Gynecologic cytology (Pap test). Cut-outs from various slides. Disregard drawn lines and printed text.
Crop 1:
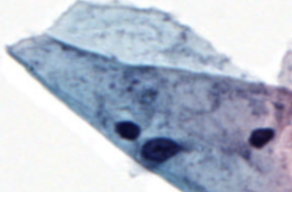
Intermediate squamous cell(s). Category: normal cellular component.
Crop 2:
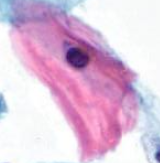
This shows superficial squamous cell(s).
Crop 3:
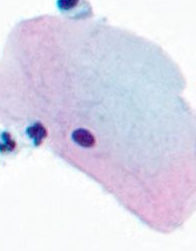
This shows superficial squamous cell(s).
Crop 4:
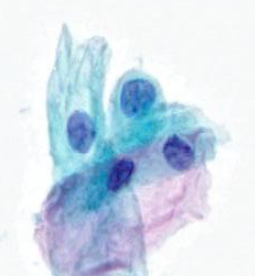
The finding here is low-grade squamous intraepithelial lesion (LSIL).
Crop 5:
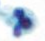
Interpretation: polymorphonuclear neutrophil(s).